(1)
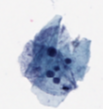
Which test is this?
Gynecologic cytology (Pap test).
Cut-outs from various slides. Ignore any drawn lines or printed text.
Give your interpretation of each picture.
This shows Gardnerella vaginalis.
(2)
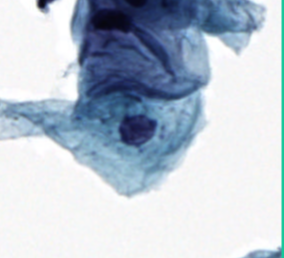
Read as intermediate squamous cell(s).